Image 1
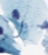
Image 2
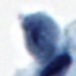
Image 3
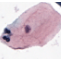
Gynecologic cytology (Pap test).
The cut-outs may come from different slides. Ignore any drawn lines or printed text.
{"image_1": "Candida spp.", "image_2": "Trichomonas vaginalis", "image_3": "superficial squamous cell(s)"}